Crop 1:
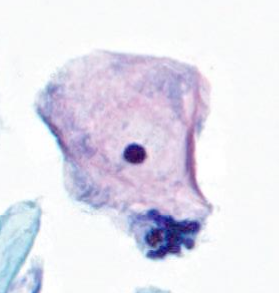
Gynecologic cytology (Pap test).
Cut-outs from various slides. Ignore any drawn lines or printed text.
{"finding": "superficial squamous cell(s)", "category": "normal cellular component"}
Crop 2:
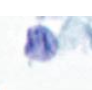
{"finding": "lymphocyte(s)"}